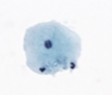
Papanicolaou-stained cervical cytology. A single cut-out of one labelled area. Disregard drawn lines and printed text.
{"finding": "intermediate squamous cell(s)", "category": "normal cellular component"}